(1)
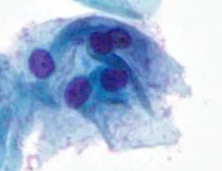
Pap test, light microscopy.
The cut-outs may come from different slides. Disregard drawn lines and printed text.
Finding: squamous metaplasia
Category: non-neoplastic finding
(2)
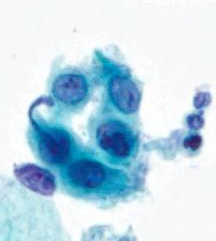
Finding: ASC-H
Category: epithelial cell abnormality, squamous
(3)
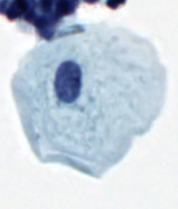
Finding: intermediate squamous cell(s)
Category: normal cellular component
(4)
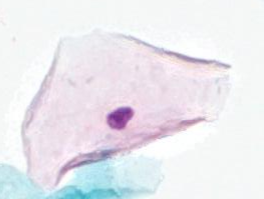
Finding: superficial squamous cell(s)
Category: normal cellular component
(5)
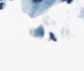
Finding: Trichomonas vaginalis
Category: organism
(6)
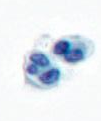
Finding: polymorphonuclear neutrophil(s)